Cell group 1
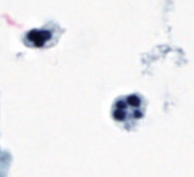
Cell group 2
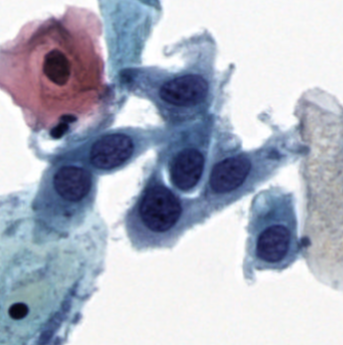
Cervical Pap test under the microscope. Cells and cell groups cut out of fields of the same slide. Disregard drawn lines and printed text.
Cell group 1: neutrophil(s)
Cell group 2: squamous metaplasia